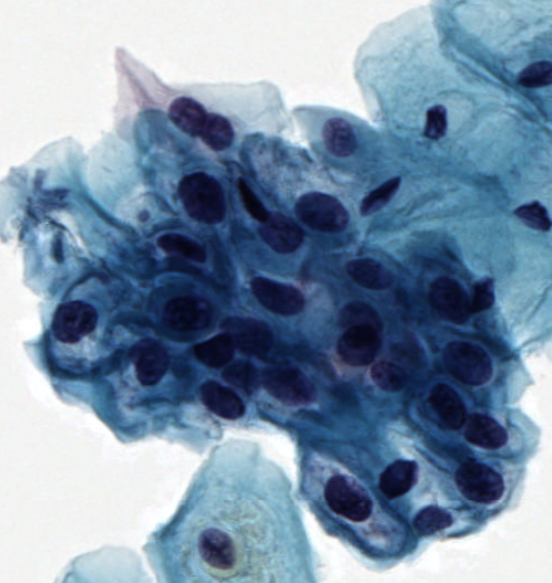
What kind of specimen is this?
Cervical cytology, Papanicolaou stain.
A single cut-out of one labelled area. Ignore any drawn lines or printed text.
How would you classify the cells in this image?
LSIL. Category: epithelial cell abnormality, squamous.